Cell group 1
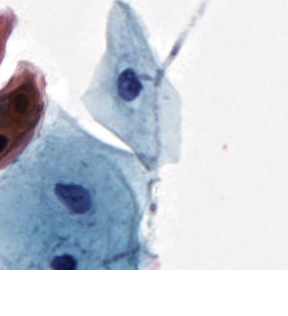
Papanicolaou-stained cervical cytology.
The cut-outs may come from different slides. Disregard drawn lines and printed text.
Fungal organisms morphologically consistent with Candida spp.
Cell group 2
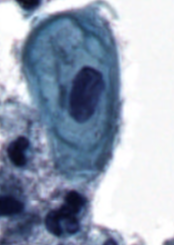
Read as ASC-US.
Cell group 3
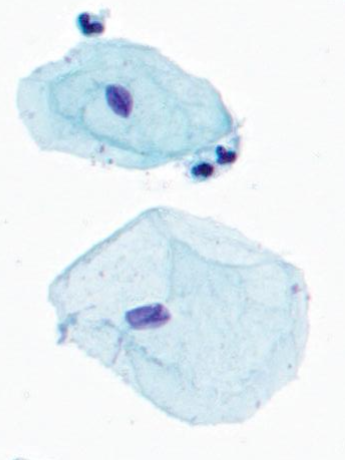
Intermediate squamous cell(s). Category: normal cellular component.